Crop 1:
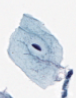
Cervical cytology, Papanicolaou stain.
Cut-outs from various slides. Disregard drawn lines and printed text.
Intermediate squamous cell(s).
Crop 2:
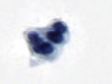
Read as neutrophil(s).
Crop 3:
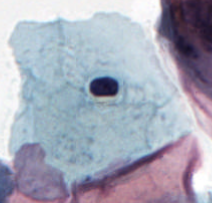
Read as intermediate squamous cell(s).